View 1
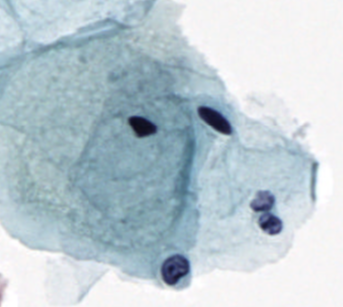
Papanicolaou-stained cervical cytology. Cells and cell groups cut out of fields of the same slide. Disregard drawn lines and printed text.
Superficial squamous cell(s). Category: normal cellular component.
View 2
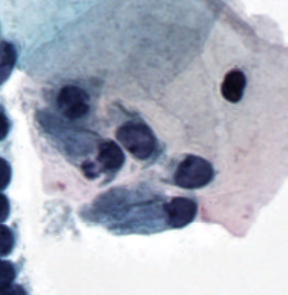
Interpretation: endocervical glandular cell(s).
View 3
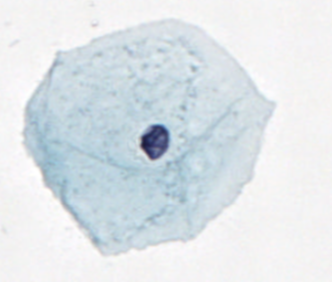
Interpretation: superficial squamous cell(s).
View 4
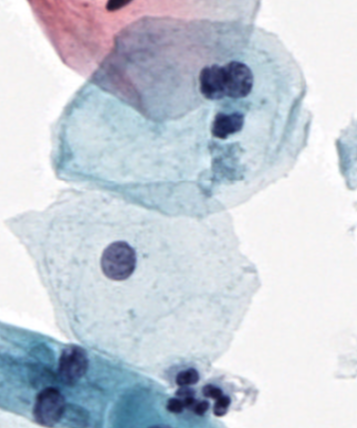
Read as intermediate squamous cell(s).
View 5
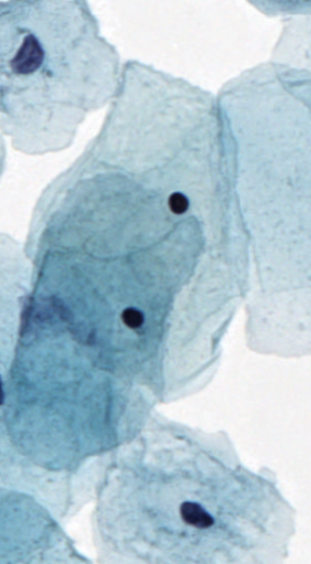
Superficial squamous cell(s). Category: normal cellular component.